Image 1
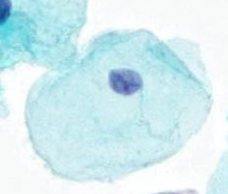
Cervical Pap test under the microscope.
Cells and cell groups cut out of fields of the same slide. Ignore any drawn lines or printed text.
Seen here: intermediate squamous cell(s) (category: normal cellular component).
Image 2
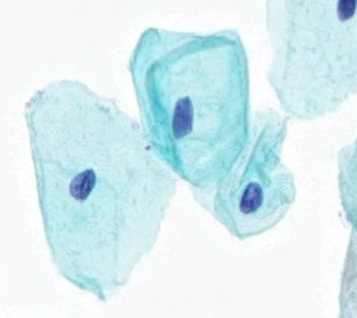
The finding here is intermediate squamous cell(s).
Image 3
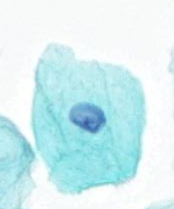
This shows intermediate squamous cell(s).
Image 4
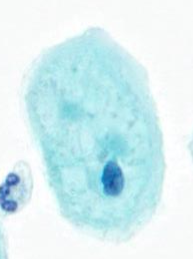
This shows intermediate squamous cell(s).